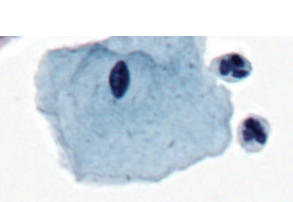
Papanicolaou-stained cervical cytology.
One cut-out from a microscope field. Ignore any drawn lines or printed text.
Intermediate squamous cell(s). Category: normal cellular component.